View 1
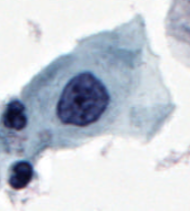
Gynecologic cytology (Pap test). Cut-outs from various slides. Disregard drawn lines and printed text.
This shows squamous cell(s) with repair.
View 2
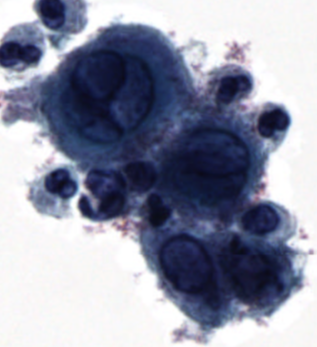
The finding here is HSV-infected cell(s).
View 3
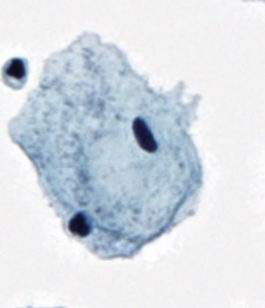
Seen here: superficial squamous cell(s) (category: normal cellular component).
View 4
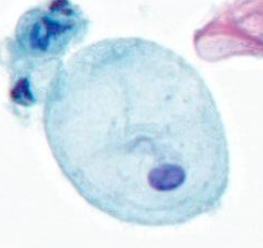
Intermediate squamous cell(s). Category: normal cellular component.
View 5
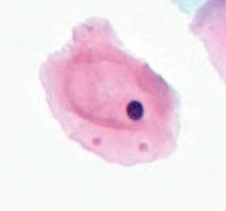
Superficial squamous cell(s). Category: normal cellular component.